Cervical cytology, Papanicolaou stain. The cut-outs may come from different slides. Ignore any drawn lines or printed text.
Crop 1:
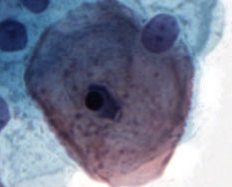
Seen here: superficial squamous cell(s) (category: normal cellular component).
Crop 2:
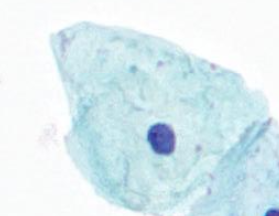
This shows intermediate squamous cell(s).